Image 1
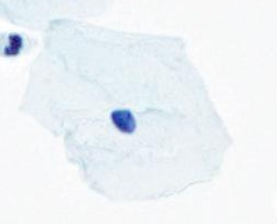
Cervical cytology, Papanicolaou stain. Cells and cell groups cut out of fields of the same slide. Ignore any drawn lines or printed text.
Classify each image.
Superficial squamous cell(s).
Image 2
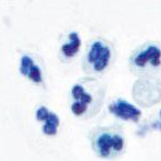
The finding here is polymorphonuclear neutrophil(s).
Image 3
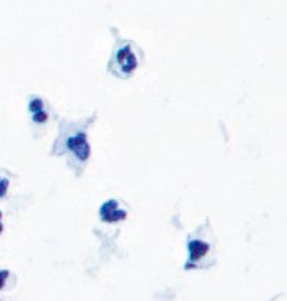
The finding here is polymorphonuclear neutrophil(s).
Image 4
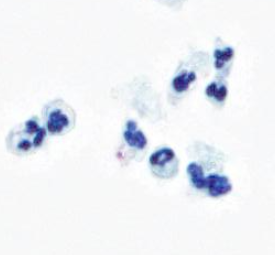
Polymorphonuclear neutrophil(s).
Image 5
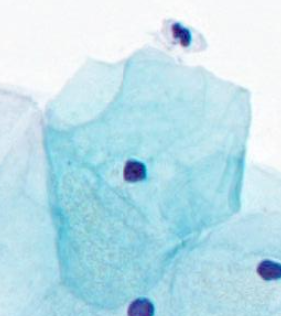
Interpretation: superficial squamous cell(s).
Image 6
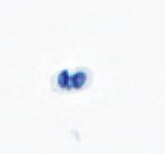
The finding here is polymorphonuclear neutrophil(s).
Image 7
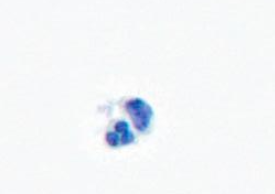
Interpretation: polymorphonuclear neutrophil(s).
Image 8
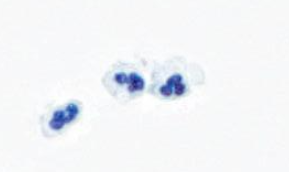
This shows polymorphonuclear neutrophil(s).